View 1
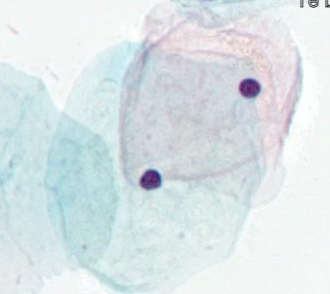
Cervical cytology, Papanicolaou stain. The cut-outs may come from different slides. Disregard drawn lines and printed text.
Superficial squamous cell(s).
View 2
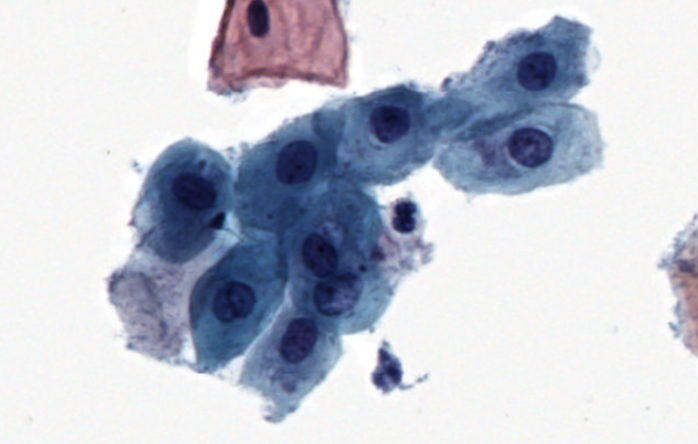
Read as squamous metaplasia.
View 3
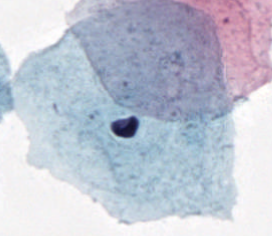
Interpretation: superficial squamous cell(s).
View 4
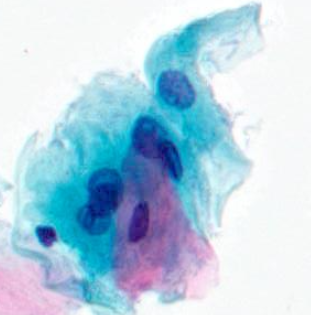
Interpretation: low-grade squamous intraepithelial lesion (LSIL).
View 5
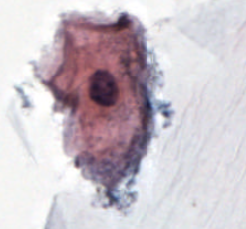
The finding here is intermediate squamous cell(s).